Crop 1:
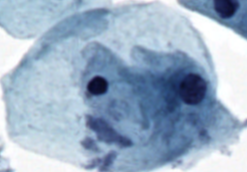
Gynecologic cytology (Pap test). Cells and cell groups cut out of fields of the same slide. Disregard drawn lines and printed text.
Finding: superficial squamous cell(s)
Category: normal cellular component
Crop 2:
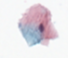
Finding: superficial squamous cell(s)
Category: normal cellular component
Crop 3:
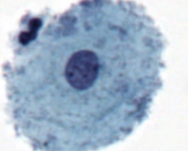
Finding: intermediate squamous cell(s)
Category: normal cellular component